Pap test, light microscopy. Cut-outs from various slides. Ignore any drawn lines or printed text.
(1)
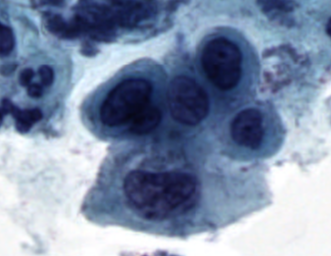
Interpretation: atypical squamous cells, cannot exclude HSIL (ASC-H).
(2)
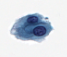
Seen here: LSIL (category: epithelial cell abnormality, squamous).
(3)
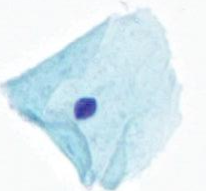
The finding here is intermediate squamous cell(s).
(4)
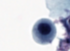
High-grade squamous intraepithelial lesion (HSIL). Category: epithelial cell abnormality, squamous.
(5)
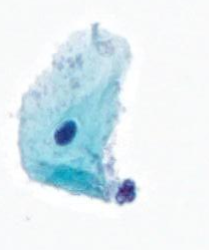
Read as intermediate squamous cell(s).